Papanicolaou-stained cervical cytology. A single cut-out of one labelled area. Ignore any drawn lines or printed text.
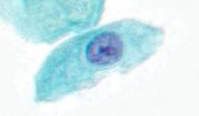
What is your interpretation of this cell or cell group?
Squamous metaplasia. Category: non-neoplastic finding.